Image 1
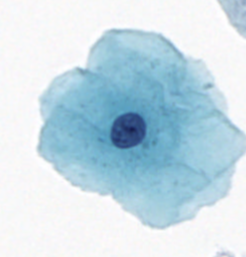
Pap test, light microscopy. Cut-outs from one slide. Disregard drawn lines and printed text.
The finding here is intermediate squamous cell(s).
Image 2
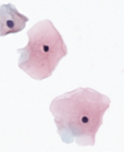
Seen here: superficial squamous cell(s) (category: normal cellular component).
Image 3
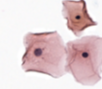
Seen here: superficial squamous cell(s) (category: normal cellular component).